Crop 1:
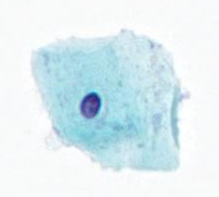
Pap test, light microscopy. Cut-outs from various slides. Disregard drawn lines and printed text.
Intermediate squamous cell(s). Category: normal cellular component.
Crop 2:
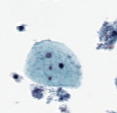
The finding here is intermediate squamous cell(s).
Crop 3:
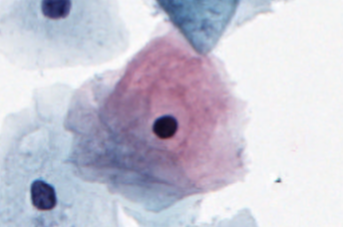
This shows superficial squamous cell(s).
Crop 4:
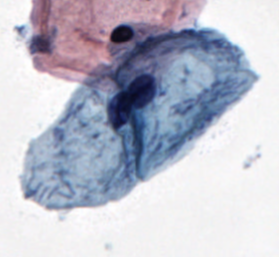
Intermediate squamous cell(s).
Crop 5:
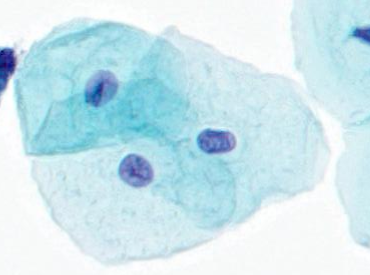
This shows intermediate squamous cell(s).
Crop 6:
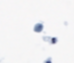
Interpretation: Trichomonas vaginalis.